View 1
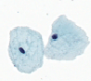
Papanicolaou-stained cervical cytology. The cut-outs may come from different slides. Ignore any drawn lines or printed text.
Intermediate squamous cell(s).
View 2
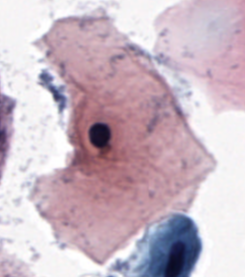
Read as superficial squamous cell(s).
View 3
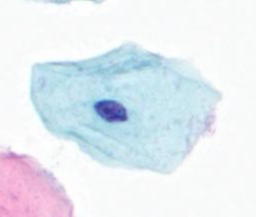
Intermediate squamous cell(s).
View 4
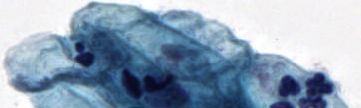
Interpretation: intermediate squamous cell(s).
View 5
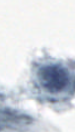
The finding here is Trichomonas vaginalis.